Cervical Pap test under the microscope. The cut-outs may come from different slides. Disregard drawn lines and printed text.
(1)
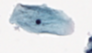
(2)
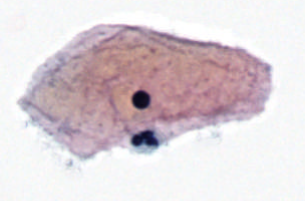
Image 1: superficial squamous cell(s)
Image 2: superficial squamous cell(s)